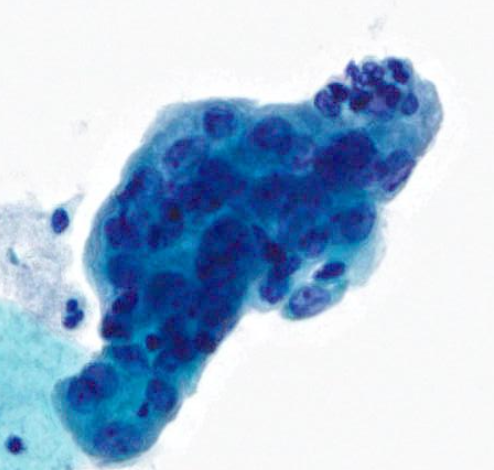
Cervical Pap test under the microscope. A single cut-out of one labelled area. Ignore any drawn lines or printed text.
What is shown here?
Read as squamous metaplasia.